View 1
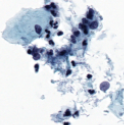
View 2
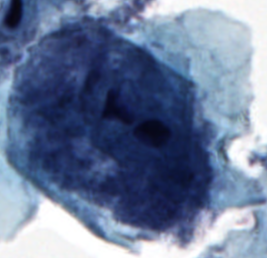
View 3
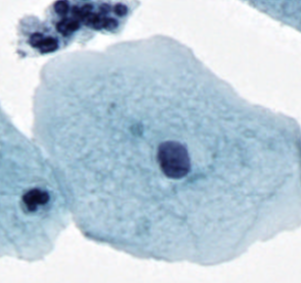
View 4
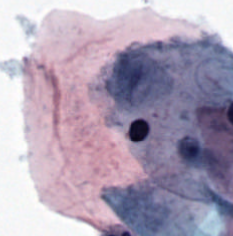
Pap test, light microscopy.
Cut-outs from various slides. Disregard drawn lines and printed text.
View 1: neutrophil(s)
View 2: Gardnerella vaginalis
View 3: intermediate squamous cell(s)
View 4: superficial squamous cell(s)